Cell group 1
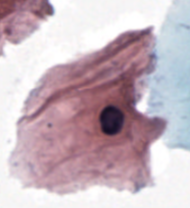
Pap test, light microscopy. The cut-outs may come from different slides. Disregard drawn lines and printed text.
Seen here: superficial squamous cell(s) (category: normal cellular component).
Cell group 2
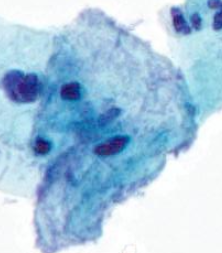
Shift in flora suggestive of bacterial vaginosis. Category: organism.
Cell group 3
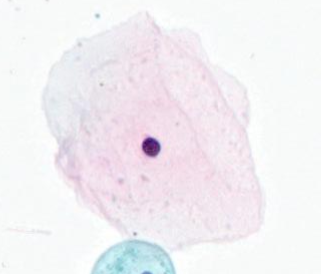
Interpretation: superficial squamous cell(s).
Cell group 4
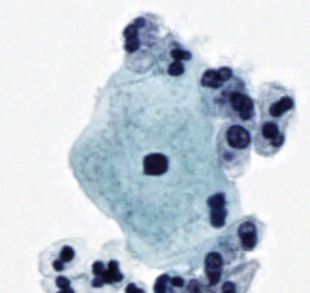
This shows superficial squamous cell(s).
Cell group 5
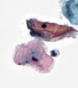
Seen here: superficial squamous cell(s) (category: normal cellular component).